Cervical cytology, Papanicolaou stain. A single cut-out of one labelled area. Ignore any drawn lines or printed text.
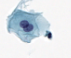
Atypical squamous cells of undetermined significance (ASC-US).